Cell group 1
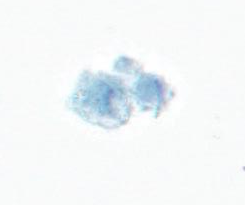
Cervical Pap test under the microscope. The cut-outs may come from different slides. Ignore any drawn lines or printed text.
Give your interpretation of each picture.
Read as Trichomonas vaginalis.
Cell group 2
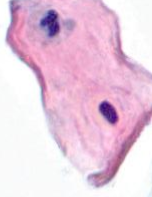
This shows superficial squamous cell(s).
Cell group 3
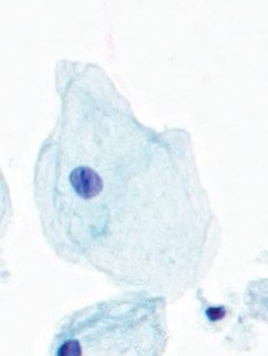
Read as intermediate squamous cell(s).
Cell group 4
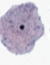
Gardnerella vaginalis (shift in flora suggestive of bacterial vaginosis). Category: organism.